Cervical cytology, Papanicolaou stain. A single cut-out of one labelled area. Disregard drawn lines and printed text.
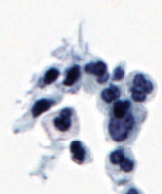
Finding: ASC-H
Category: epithelial cell abnormality, squamous